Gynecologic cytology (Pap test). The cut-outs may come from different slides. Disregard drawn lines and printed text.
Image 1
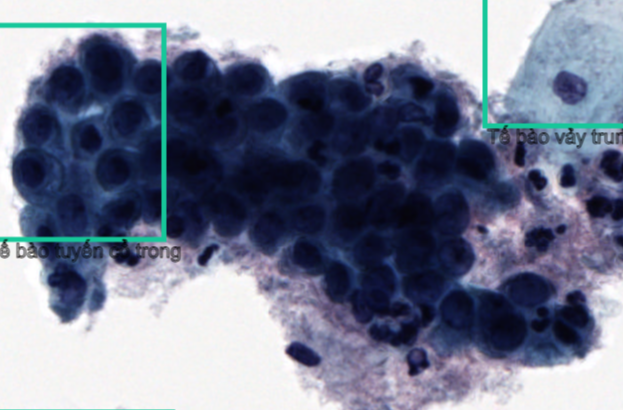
The finding here is endocervical cell(s).
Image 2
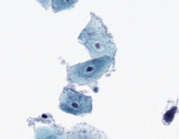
Squamous cell(s) with a perinuclear halo.
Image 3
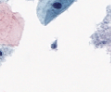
Trichomonas vaginalis.
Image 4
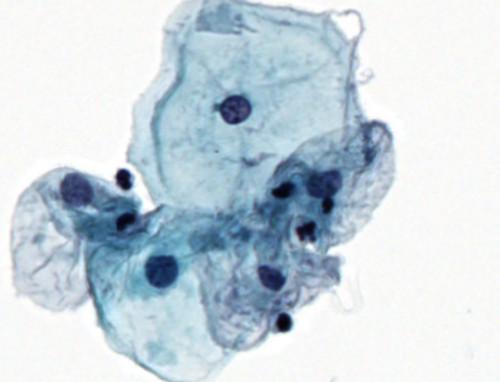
Read as intermediate squamous cell(s).
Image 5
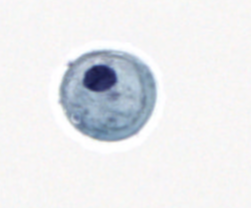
Read as parabasal cell(s).